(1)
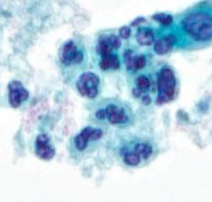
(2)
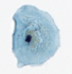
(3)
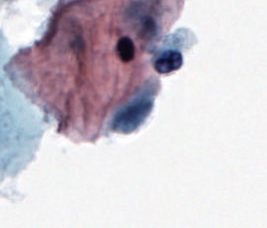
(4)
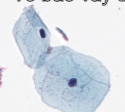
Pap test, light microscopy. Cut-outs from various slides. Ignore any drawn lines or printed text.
Image 1: neutrophil(s)
Image 2: superficial squamous cell(s)
Image 3: Trichomonas vaginalis
Image 4: intermediate squamous cell(s)